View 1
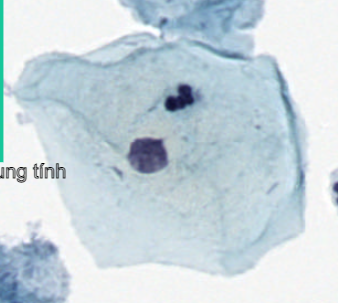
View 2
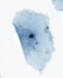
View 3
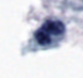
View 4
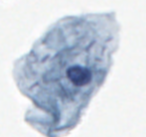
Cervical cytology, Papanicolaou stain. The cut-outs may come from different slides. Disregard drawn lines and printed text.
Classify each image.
View 1: intermediate squamous cell(s)
View 2: superficial squamous cell(s)
View 3: neutrophil(s)
View 4: intermediate squamous cell(s)